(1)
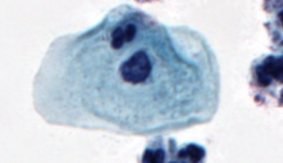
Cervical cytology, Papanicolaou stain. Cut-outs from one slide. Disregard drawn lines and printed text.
Finding: intermediate squamous cell(s)
Category: normal cellular component
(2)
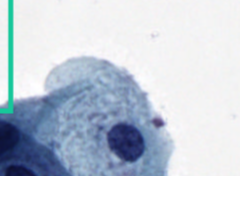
Finding: intermediate squamous cell(s)
Category: normal cellular component
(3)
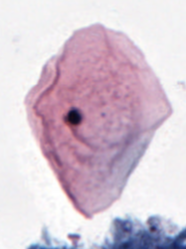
Finding: superficial squamous cell(s)
Category: normal cellular component